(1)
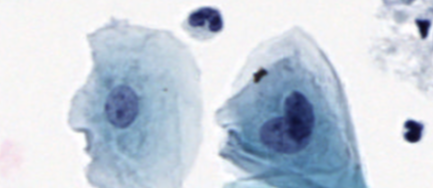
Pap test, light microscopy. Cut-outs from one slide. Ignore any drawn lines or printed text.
Intermediate squamous cell(s). Category: normal cellular component.
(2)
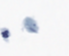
This shows Trichomonas vaginalis.
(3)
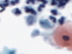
Seen here: Trichomonas vaginalis (category: organism).
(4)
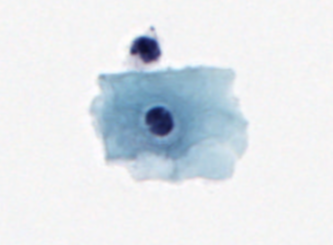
This shows superficial squamous cell(s).
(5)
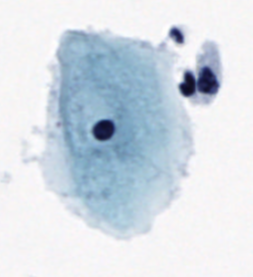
Read as superficial squamous cell(s).
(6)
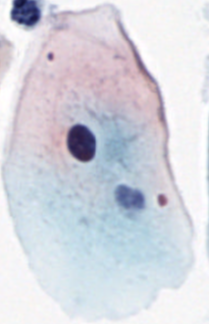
Superficial squamous cell(s). Category: normal cellular component.